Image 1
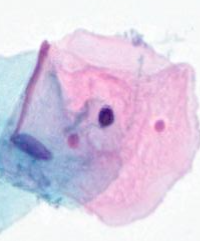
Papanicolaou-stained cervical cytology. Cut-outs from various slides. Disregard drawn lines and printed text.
Finding: superficial squamous cell(s)
Category: normal cellular component
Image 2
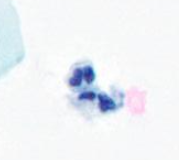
Finding: neutrophil(s)